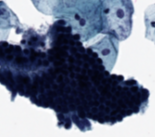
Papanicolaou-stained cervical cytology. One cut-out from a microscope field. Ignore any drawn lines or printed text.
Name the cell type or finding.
The finding here is endocervical glandular cell(s).